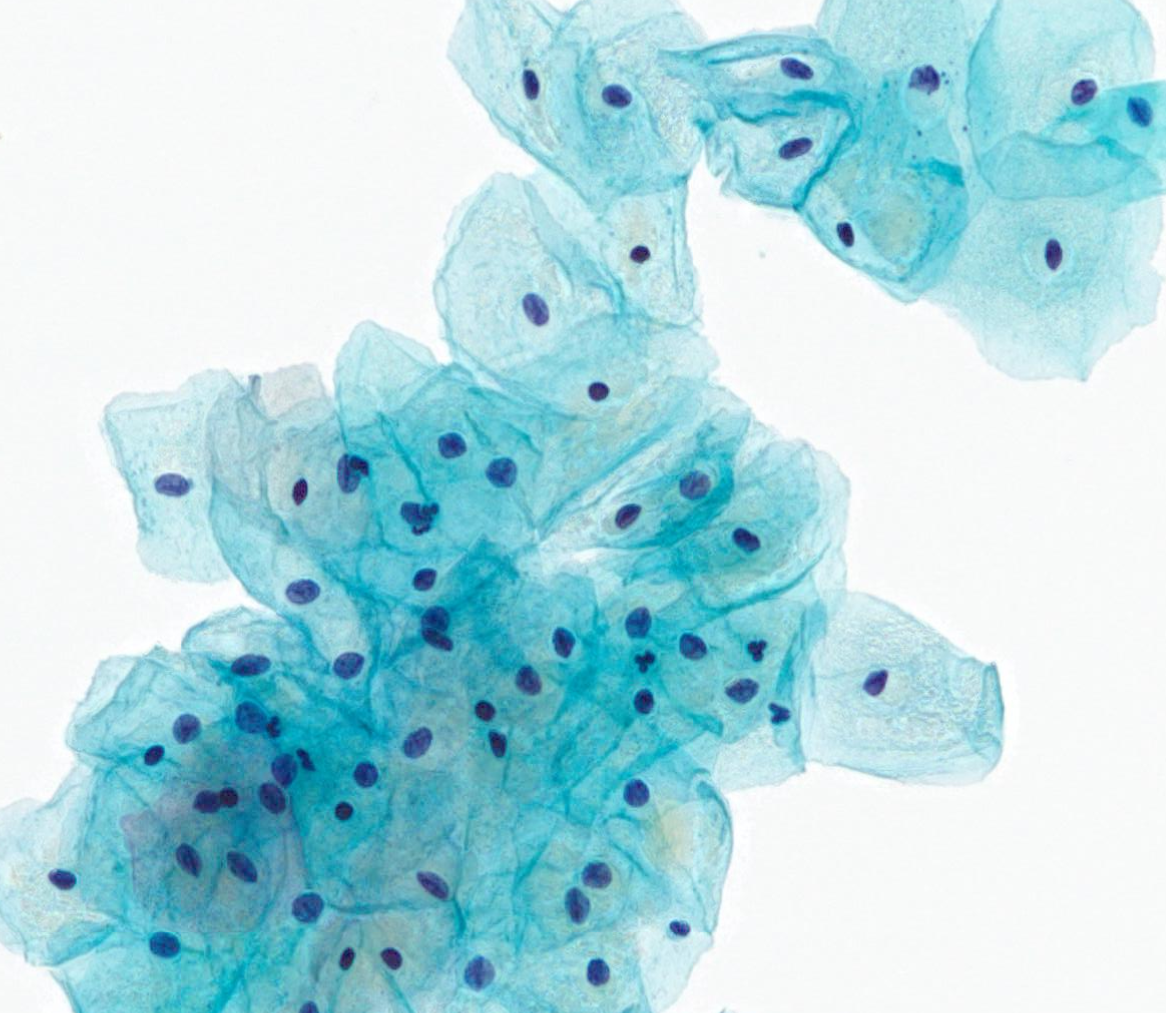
Cervical Pap test under the microscope.
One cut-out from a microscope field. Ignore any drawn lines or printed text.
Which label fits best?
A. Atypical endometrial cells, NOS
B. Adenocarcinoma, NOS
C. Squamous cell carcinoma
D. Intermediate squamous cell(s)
D. Intermediate squamous cell(s)